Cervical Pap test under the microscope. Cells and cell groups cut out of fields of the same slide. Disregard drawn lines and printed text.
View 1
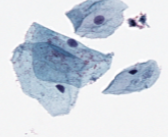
{"finding": "intermediate squamous cell(s)", "category": "normal cellular component"}
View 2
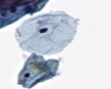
{"finding": "intermediate squamous cell(s)", "category": "normal cellular component"}
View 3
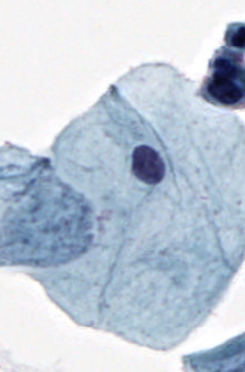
{"finding": "intermediate squamous cell(s)", "category": "normal cellular component"}
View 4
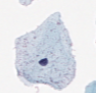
{"finding": "intermediate squamous cell(s)", "category": "normal cellular component"}
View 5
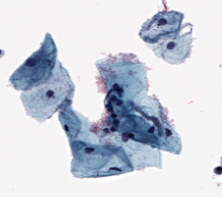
{"finding": "intermediate squamous cell(s)", "category": "normal cellular component"}